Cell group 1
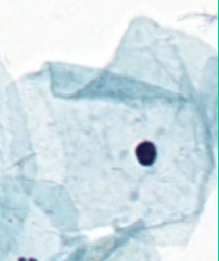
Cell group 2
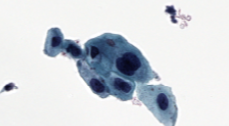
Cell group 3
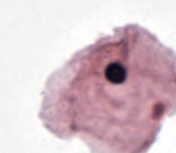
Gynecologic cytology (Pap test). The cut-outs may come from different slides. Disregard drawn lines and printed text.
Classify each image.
Cell group 1: intermediate squamous cell(s)
Cell group 2: ASC-H
Cell group 3: superficial squamous cell(s)